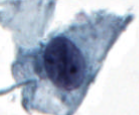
Gynecologic cytology (Pap test).
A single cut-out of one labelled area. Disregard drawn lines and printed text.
This shows low-grade squamous intraepithelial lesion (LSIL).